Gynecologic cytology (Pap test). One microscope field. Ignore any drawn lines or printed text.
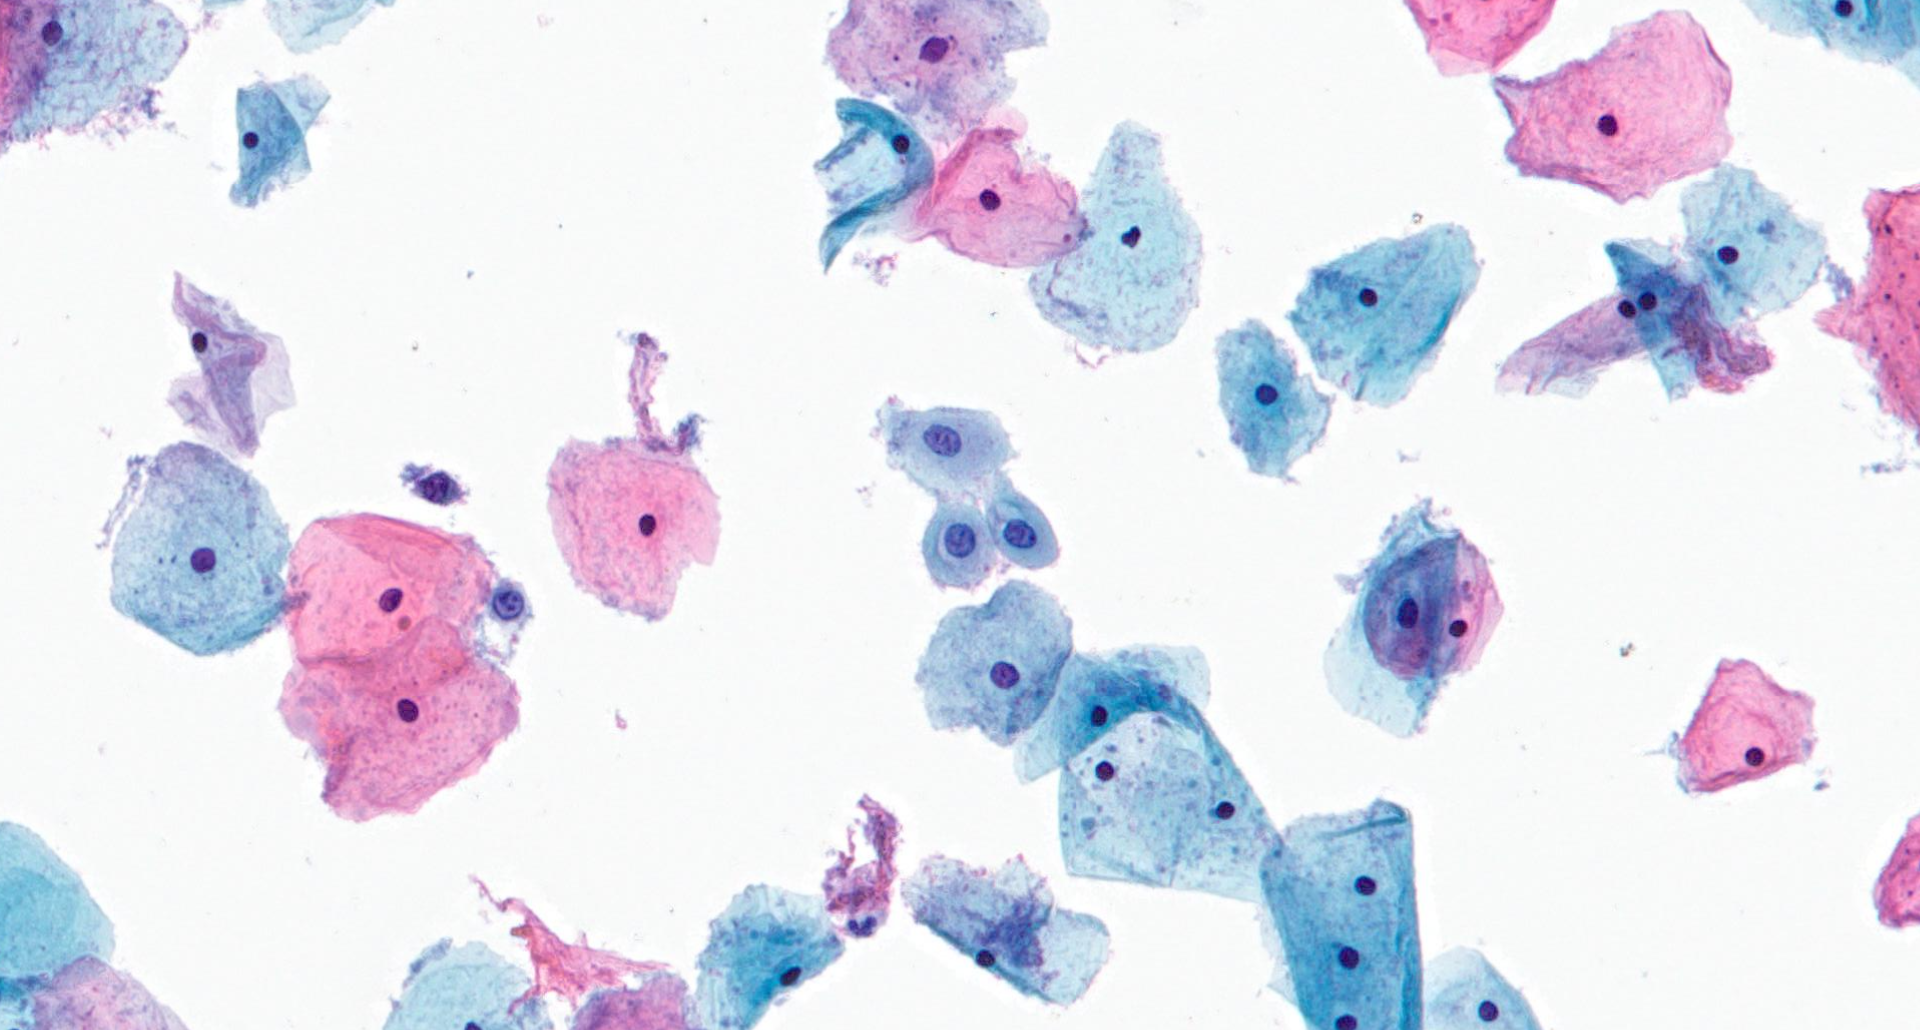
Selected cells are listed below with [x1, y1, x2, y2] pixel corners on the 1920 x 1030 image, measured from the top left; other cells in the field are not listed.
Superficial squamous cell(s) at [536, 394, 737, 635]
Squamous metaplasia at [849, 350, 1077, 613]
Superficial squamous cell(s) at [865, 126, 1118, 300]